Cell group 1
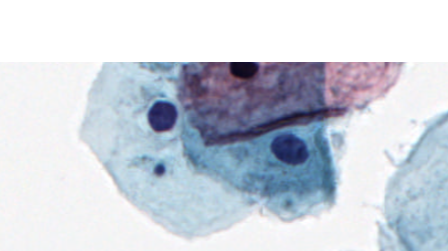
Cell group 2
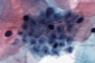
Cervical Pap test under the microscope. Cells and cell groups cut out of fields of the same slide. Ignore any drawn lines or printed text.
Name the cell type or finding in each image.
Cell group 1: intermediate squamous cell(s)
Cell group 2: endocervical cell(s)